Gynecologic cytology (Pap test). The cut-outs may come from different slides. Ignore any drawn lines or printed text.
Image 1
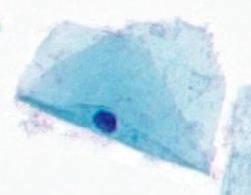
Finding: intermediate squamous cell(s)
Category: normal cellular component
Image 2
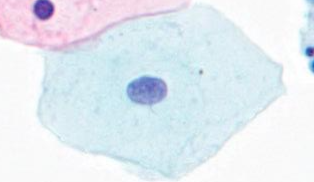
Finding: intermediate squamous cell(s)
Category: normal cellular component
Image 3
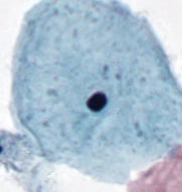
Finding: superficial squamous cell(s)
Category: normal cellular component
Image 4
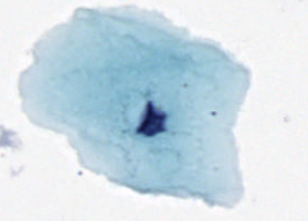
Finding: intermediate squamous cell(s)
Category: normal cellular component
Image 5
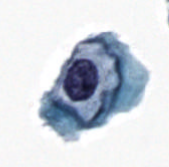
Finding: LSIL
Category: epithelial cell abnormality, squamous